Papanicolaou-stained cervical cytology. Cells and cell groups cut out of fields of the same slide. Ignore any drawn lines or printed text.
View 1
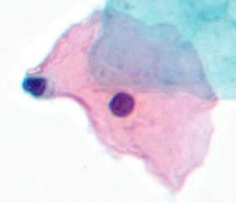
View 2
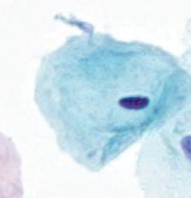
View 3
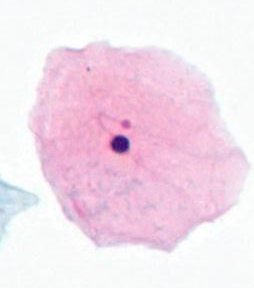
View 1: superficial squamous cell(s)
View 2: superficial squamous cell(s)
View 3: superficial squamous cell(s)